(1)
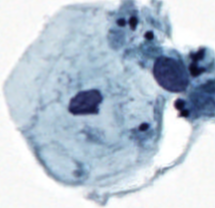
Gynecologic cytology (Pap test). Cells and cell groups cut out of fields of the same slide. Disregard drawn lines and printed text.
This shows superficial squamous cell(s).
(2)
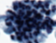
Seen here: endocervical cell(s) (category: normal cellular component).
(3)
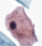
Read as superficial squamous cell(s).
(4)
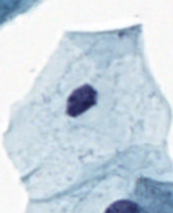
Seen here: intermediate squamous cell(s) (category: normal cellular component).
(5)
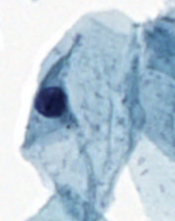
Seen here: intermediate squamous cell(s) (category: normal cellular component).